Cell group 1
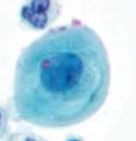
Gynecologic cytology (Pap test).
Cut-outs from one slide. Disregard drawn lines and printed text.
{"finding": "squamous metaplasia", "category": "non-neoplastic finding"}
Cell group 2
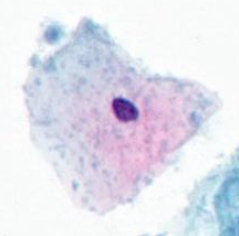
{"finding": "superficial squamous cell(s)", "category": "normal cellular component"}
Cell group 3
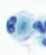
{"finding": "Trichomonas vaginalis", "category": "organism"}
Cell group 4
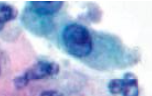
{"finding": "squamous metaplasia", "category": "non-neoplastic finding"}